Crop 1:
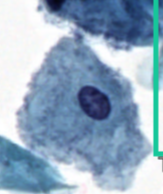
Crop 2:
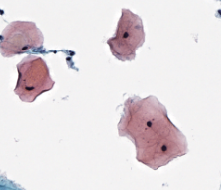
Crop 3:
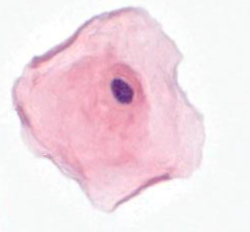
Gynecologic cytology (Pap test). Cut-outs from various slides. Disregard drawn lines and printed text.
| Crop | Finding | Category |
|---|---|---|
| 1 | intermediate squamous cell(s) | normal cellular component |
| 2 | superficial squamous cell(s) | normal cellular component |
| 3 | superficial squamous cell(s) | normal cellular component |